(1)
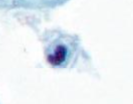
Cervical cytology, Papanicolaou stain.
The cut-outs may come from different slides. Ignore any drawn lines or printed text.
{"finding": "neutrophil(s)"}
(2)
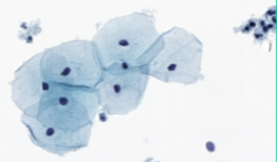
{"finding": "superficial squamous cell(s)", "category": "normal cellular component"}
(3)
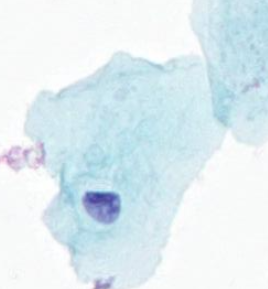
{"finding": "intermediate squamous cell(s)", "category": "normal cellular component"}
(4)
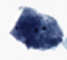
{"finding": "Gardnerella vaginalis", "category": "organism"}
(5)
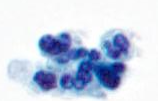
{"finding": "neutrophil(s)"}
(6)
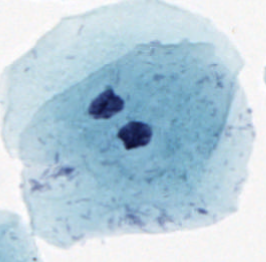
{"finding": "intermediate squamous cell(s)", "category": "normal cellular component"}
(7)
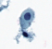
{"finding": "parabasal cell(s)", "category": "normal cellular component"}
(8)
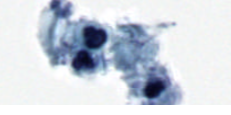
{"finding": "neutrophil(s)"}